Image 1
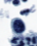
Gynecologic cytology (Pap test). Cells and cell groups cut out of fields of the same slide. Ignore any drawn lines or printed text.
{"finding": "ASC-H", "category": "epithelial cell abnormality, squamous"}
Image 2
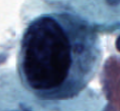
{"finding": "HSIL", "category": "epithelial cell abnormality, squamous"}
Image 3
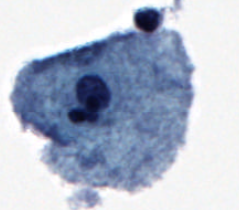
{"finding": "Gardnerella vaginalis", "category": "organism"}
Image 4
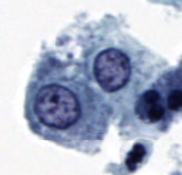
{"finding": "squamous cell(s) with repair", "category": "non-neoplastic finding"}